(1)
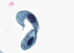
Cervical cytology, Papanicolaou stain.
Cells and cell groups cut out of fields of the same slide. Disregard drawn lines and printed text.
Interpretation: squamous metaplasia.
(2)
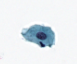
Read as squamous metaplasia.
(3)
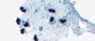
This shows polymorphonuclear neutrophil(s).
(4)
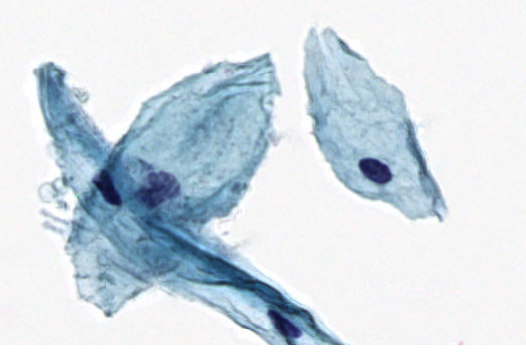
Intermediate squamous cell(s).
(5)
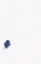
This shows polymorphonuclear neutrophil(s).